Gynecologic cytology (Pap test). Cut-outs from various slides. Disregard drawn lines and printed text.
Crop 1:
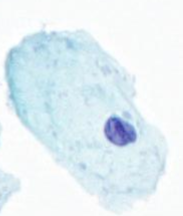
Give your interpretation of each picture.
Intermediate squamous cell(s).
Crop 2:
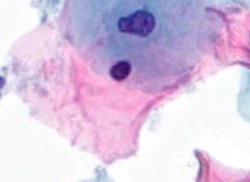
The finding here is superficial squamous cell(s).
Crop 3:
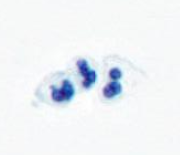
Interpretation: polymorphonuclear neutrophil(s).
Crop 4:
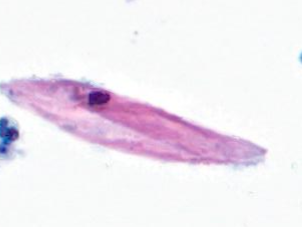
Interpretation: superficial squamous cell(s).
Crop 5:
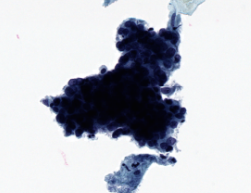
The finding here is atypical squamous cells, cannot exclude HSIL (ASC-H).
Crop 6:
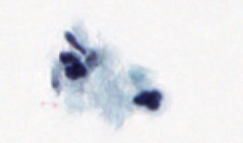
This shows polymorphonuclear neutrophil(s).
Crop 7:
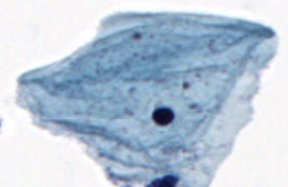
Seen here: superficial squamous cell(s) (category: normal cellular component).
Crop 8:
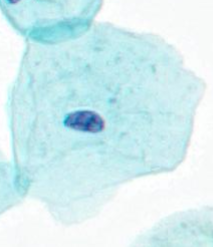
This shows intermediate squamous cell(s).